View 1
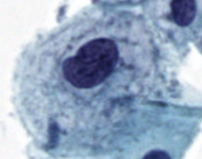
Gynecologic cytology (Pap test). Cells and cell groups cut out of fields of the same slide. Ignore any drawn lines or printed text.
This shows atypical squamous cells of undetermined significance (ASC-US).
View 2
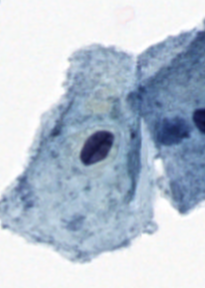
This shows intermediate squamous cell(s).
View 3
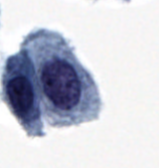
Interpretation: squamous metaplasia.